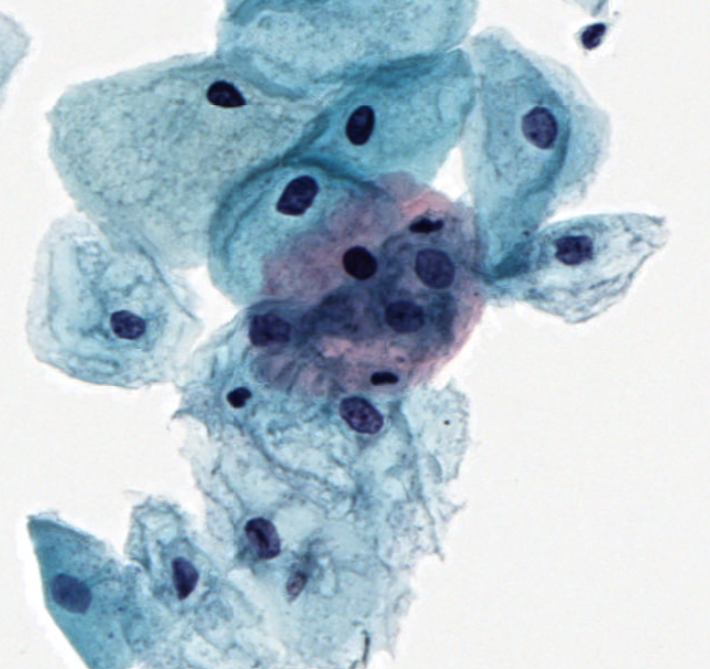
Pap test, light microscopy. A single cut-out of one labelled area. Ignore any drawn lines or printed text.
{"finding": "intermediate squamous cell(s)", "category": "normal cellular component"}